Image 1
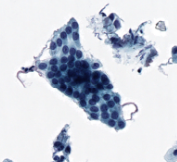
Cervical cytology, Papanicolaou stain.
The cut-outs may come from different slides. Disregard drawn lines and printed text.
Endocervical cell(s).
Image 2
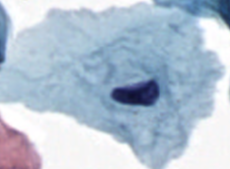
Superficial squamous cell(s).
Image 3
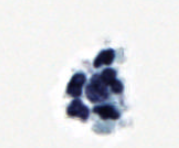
The finding here is polymorphonuclear neutrophil(s).